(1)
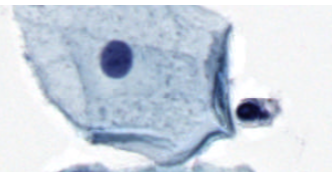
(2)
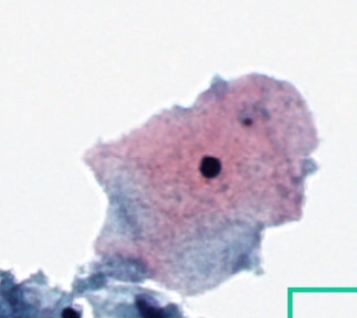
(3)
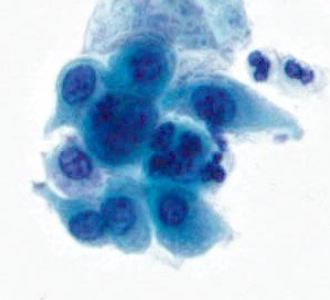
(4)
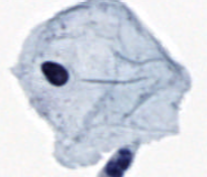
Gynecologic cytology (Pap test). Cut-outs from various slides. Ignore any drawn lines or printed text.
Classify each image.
Image 1: intermediate squamous cell(s)
Image 2: superficial squamous cell(s)
Image 3: squamous metaplasia
Image 4: superficial squamous cell(s)